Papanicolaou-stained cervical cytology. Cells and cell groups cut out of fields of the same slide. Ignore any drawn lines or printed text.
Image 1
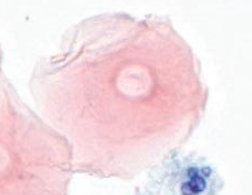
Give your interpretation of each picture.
The finding here is superficial squamous cell(s).
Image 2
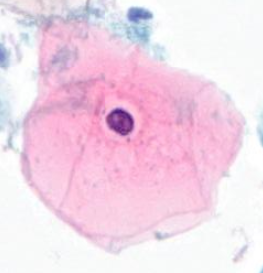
This shows squamous cell(s) with a perinuclear halo.
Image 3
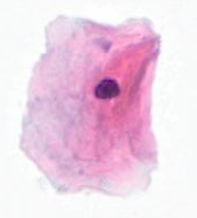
The finding here is superficial squamous cell(s).